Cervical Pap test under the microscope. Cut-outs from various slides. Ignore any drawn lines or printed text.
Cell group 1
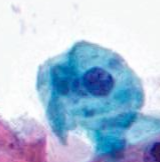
This shows intermediate squamous cell(s).
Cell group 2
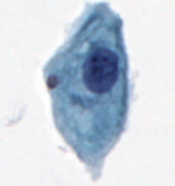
The finding here is intermediate squamous cell(s).
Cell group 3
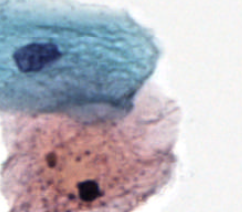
Interpretation: intermediate squamous cell(s).